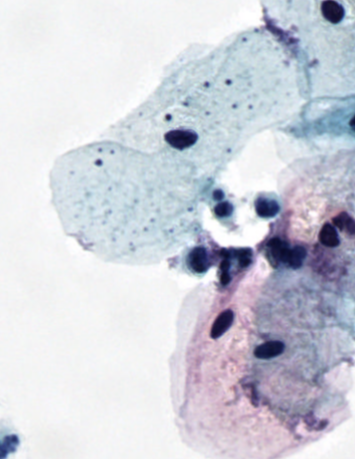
Gynecologic cytology (Pap test).
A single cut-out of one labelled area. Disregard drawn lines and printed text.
Finding: superficial squamous cell(s)
Category: normal cellular component